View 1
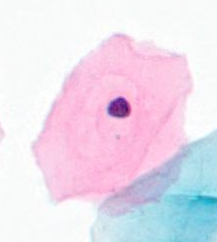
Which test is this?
Papanicolaou-stained cervical cytology.
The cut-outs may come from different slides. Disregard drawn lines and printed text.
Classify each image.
Interpretation: superficial squamous cell(s).
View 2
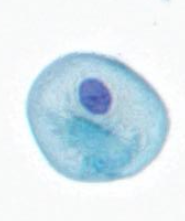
Parabasal cell(s).